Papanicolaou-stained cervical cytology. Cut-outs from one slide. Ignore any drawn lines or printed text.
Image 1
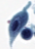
Seen here: squamous metaplasia (category: non-neoplastic finding).
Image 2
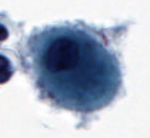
Seen here: parabasal cell(s) (category: normal cellular component).
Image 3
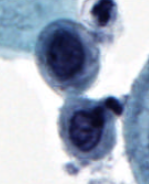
Basal cell(s).
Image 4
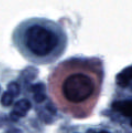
The finding here is basal cell(s).
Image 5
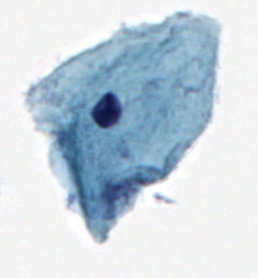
Read as intermediate squamous cell(s).
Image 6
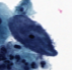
Gardnerella vaginalis. Category: organism.